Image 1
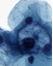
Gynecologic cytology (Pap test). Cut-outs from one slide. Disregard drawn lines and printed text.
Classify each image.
The finding here is LSIL.
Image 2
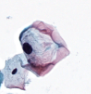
The finding here is LSIL.
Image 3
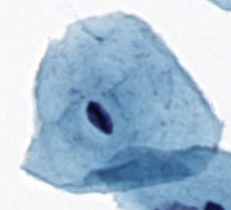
Intermediate squamous cell(s).